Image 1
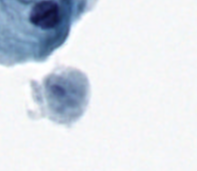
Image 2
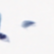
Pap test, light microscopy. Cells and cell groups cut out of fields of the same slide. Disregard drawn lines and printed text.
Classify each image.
Image 1: Trichomonas vaginalis
Image 2: Trichomonas vaginalis